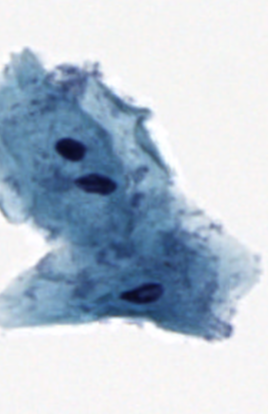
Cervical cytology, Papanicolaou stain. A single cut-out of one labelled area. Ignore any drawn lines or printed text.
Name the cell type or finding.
Gardnerella vaginalis.